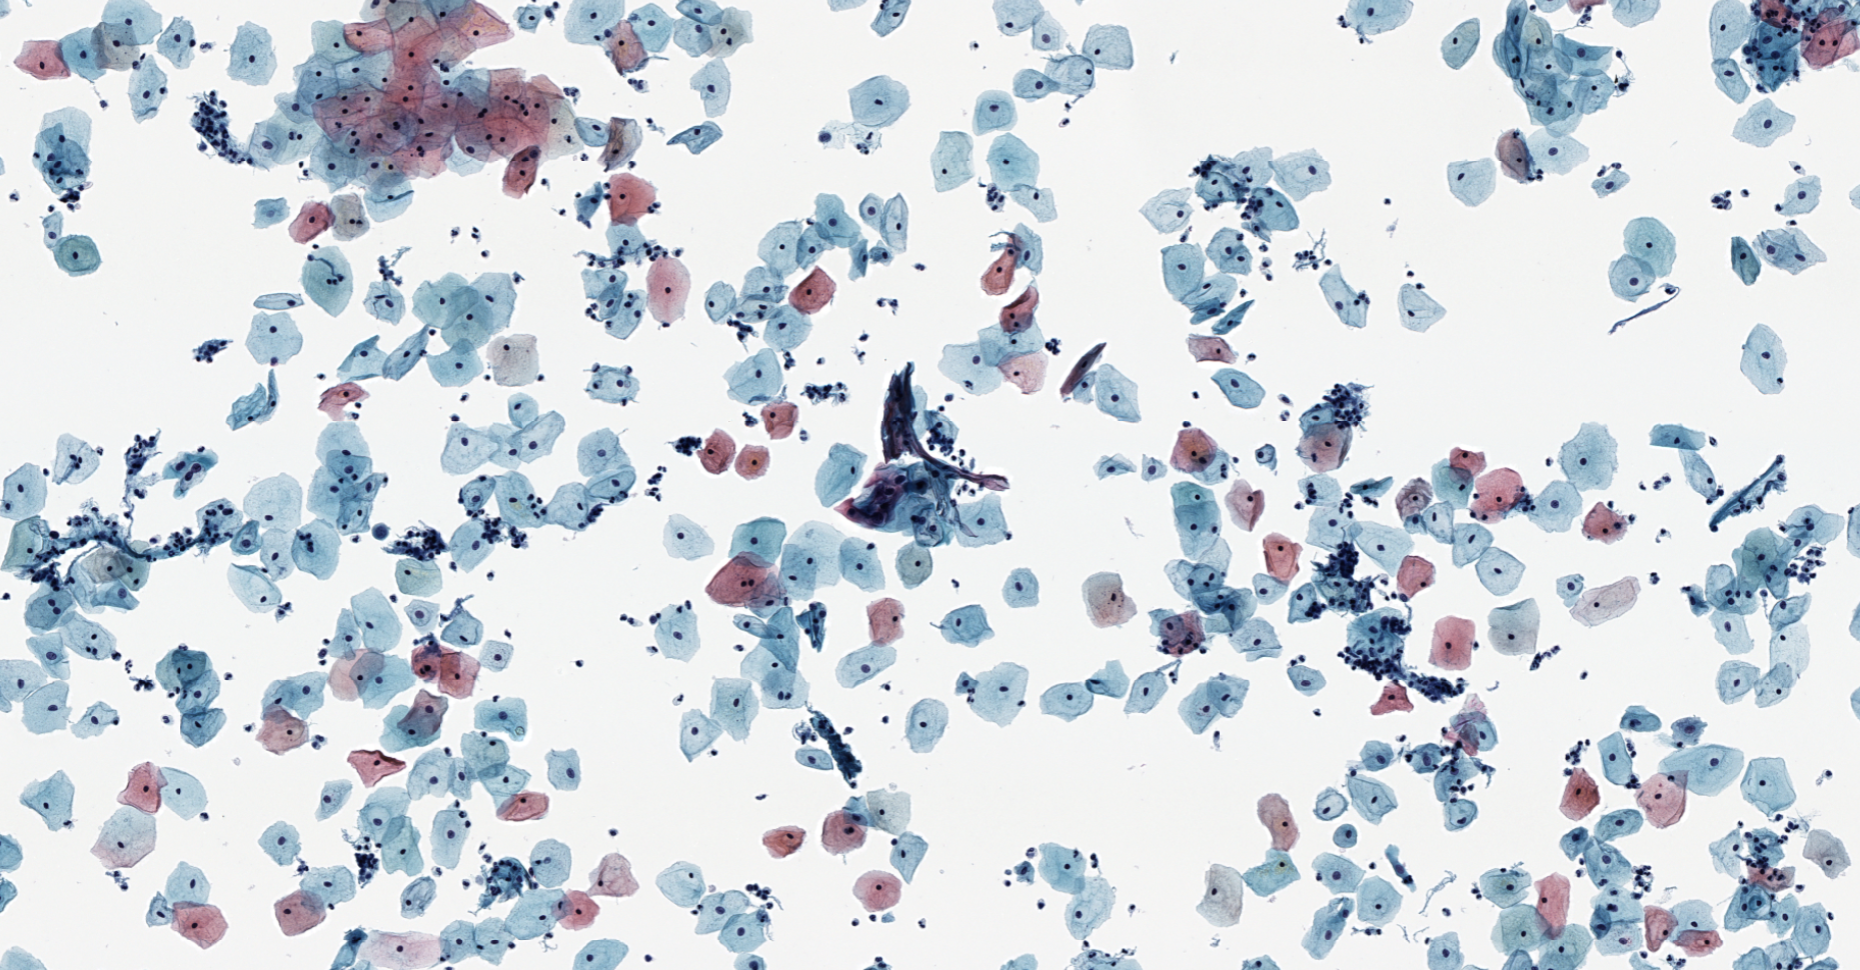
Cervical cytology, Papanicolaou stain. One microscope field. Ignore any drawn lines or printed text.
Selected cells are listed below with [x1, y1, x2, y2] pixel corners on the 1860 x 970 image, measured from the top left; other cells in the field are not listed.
- [301, 435, 394, 556]: intermediate squamous cell(s)
- [382, 272, 539, 414]: intermediate squamous cell(s)
- [461, 414, 681, 563]: intermediate squamous cell(s)
- [845, 432, 1019, 576]: LSIL
- [906, 81, 1089, 225]: intermediate squamous cell(s)
- [1154, 149, 1335, 309]: intermediate squamous cell(s)
- [1479, 20, 1620, 160]: intermediate squamous cell(s)